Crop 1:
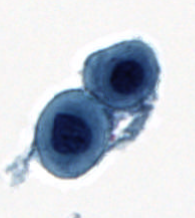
Cervical Pap test under the microscope.
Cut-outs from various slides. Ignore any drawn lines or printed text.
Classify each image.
Interpretation: parabasal cell(s).
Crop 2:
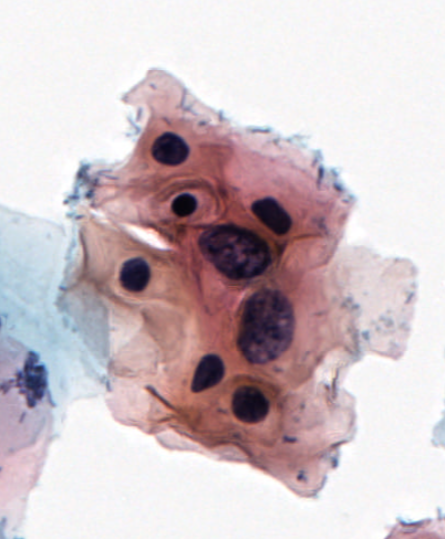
Read as low-grade squamous intraepithelial lesion (LSIL).
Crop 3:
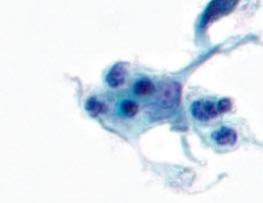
Read as neutrophil(s).
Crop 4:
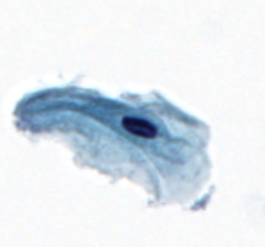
Read as intermediate squamous cell(s).
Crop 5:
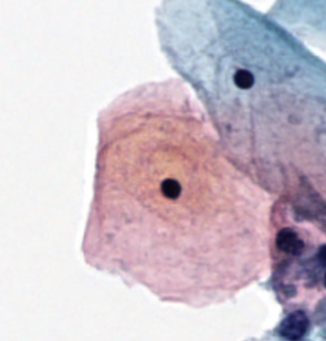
Interpretation: superficial squamous cell(s).
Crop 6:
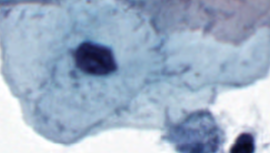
The finding here is superficial squamous cell(s).
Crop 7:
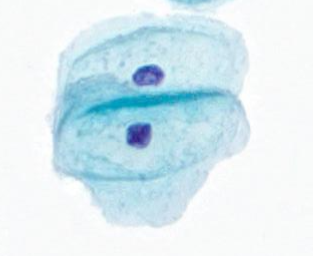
Intermediate squamous cell(s).
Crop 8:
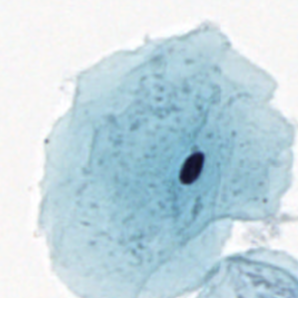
The finding here is superficial squamous cell(s).